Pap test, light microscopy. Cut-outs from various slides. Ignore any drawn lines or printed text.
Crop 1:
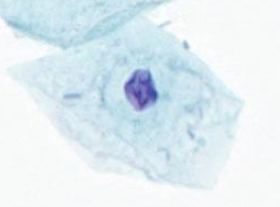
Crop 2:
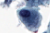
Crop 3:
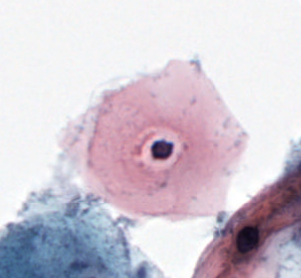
{"crop_1": "superficial squamous cell(s)", "crop_2": "LSIL", "crop_3": "squamous cell(s) with a perinuclear halo"}